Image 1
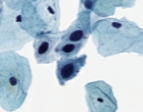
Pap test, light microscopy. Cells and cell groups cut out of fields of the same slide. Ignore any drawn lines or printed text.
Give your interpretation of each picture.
Atypical squamous cells, cannot exclude HSIL (ASC-H).
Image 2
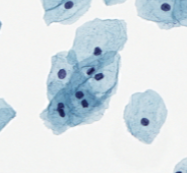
This shows intermediate squamous cell(s).
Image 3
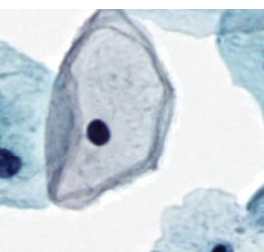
The finding here is superficial squamous cell(s).
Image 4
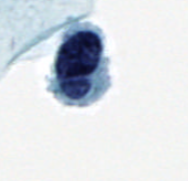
Interpretation: atypical squamous cells, cannot exclude HSIL (ASC-H).
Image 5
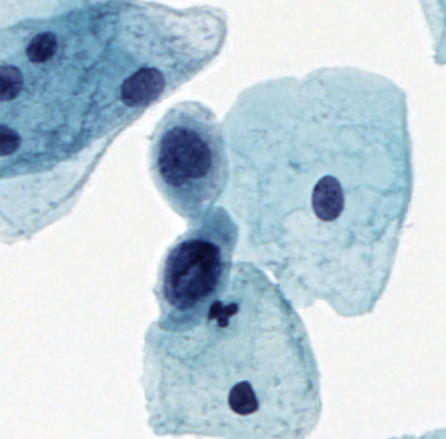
Interpretation: atypical squamous cells, cannot exclude HSIL (ASC-H).